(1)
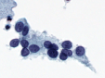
Pap test, light microscopy.
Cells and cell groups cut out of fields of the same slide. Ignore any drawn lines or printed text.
{"finding": "ASC-H", "category": "epithelial cell abnormality, squamous"}
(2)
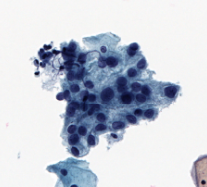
{"finding": "LSIL", "category": "epithelial cell abnormality, squamous"}
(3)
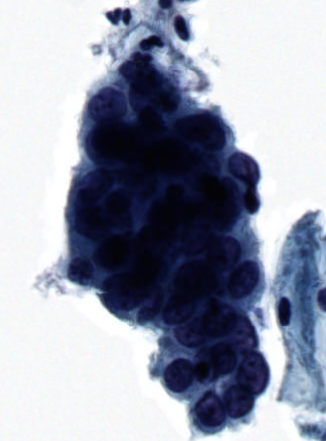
{"finding": "HSIL", "category": "epithelial cell abnormality, squamous"}
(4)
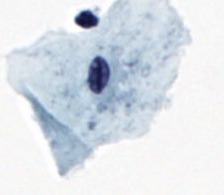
{"finding": "intermediate squamous cell(s)", "category": "normal cellular component"}